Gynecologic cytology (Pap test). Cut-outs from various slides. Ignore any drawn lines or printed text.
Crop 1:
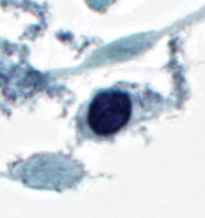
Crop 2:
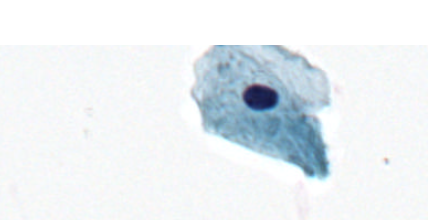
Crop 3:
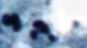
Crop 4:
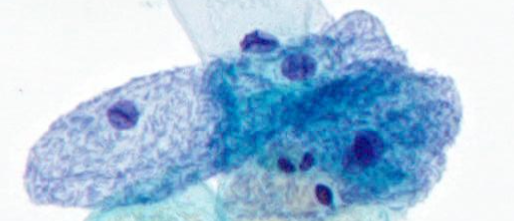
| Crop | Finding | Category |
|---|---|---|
| 1 | high-grade squamous intraepithelial lesion (HSIL) | epithelial cell abnormality, squamous |
| 2 | intermediate squamous cell(s) | normal cellular component |
| 3 | neutrophil(s) | - |
| 4 | Gardnerella vaginalis (shift in flora suggestive of bacterial vaginosis) | organism |